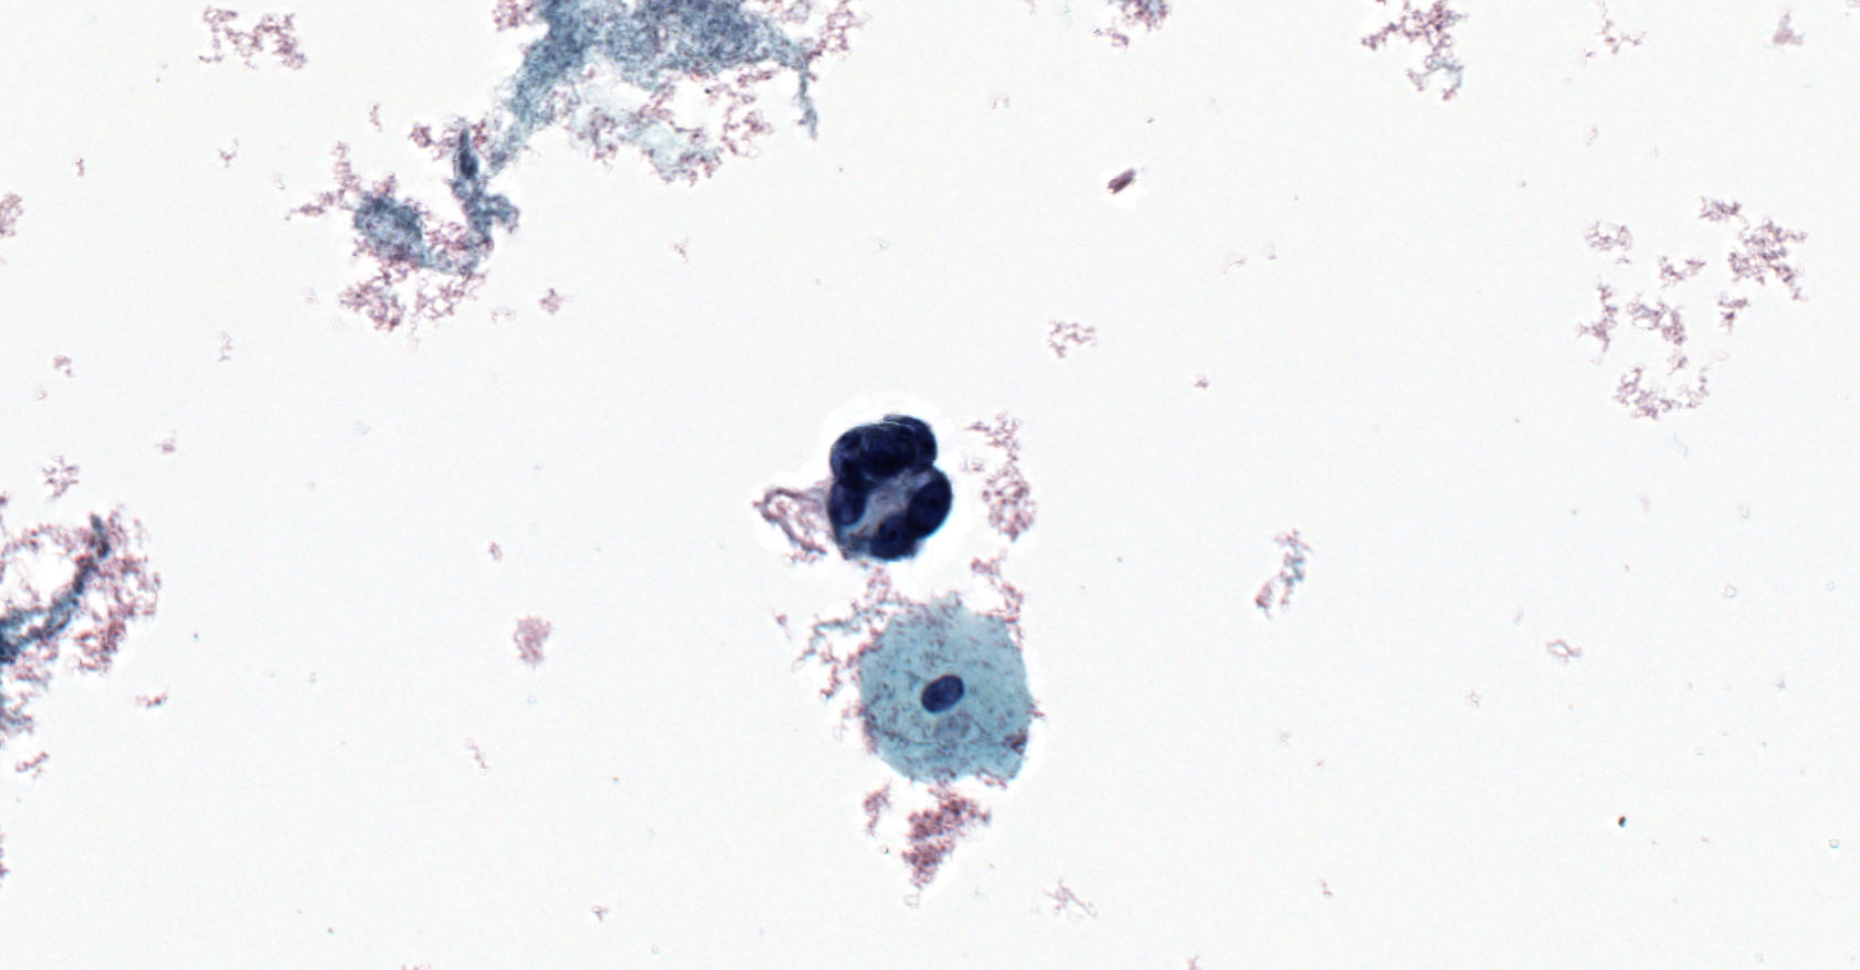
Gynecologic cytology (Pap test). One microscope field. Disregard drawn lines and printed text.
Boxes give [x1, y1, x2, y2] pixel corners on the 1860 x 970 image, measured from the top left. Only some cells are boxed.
- [828, 598, 1108, 842]: intermediate squamous cell(s)